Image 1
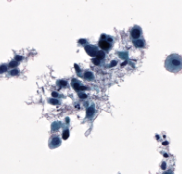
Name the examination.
Gynecologic cytology (Pap test).
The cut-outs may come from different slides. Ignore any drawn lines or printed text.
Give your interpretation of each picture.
The finding here is squamous cell carcinoma (SCC).
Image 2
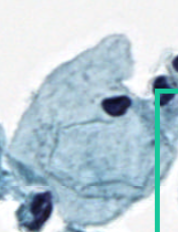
Seen here: intermediate squamous cell(s) (category: normal cellular component).
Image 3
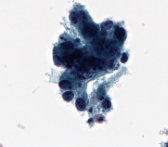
Seen here: HSIL (category: epithelial cell abnormality, squamous).
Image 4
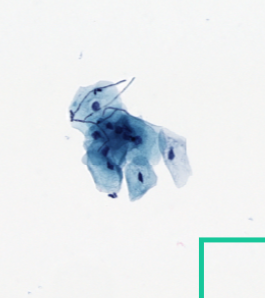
This shows fungal organisms morphologically consistent with Candida spp.